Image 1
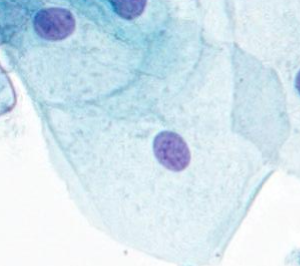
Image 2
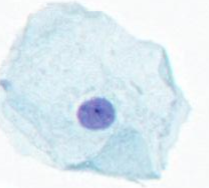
Cervical cytology, Papanicolaou stain.
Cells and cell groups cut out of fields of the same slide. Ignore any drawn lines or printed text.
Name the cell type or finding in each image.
Image 1: intermediate squamous cell(s)
Image 2: intermediate squamous cell(s)